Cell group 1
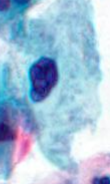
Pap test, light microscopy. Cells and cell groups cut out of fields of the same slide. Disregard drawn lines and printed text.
Interpretation: ASC-US.
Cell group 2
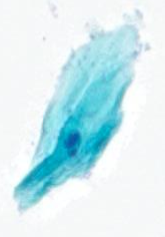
The finding here is superficial squamous cell(s).
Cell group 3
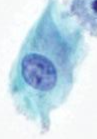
ASC-US. Category: epithelial cell abnormality, squamous.
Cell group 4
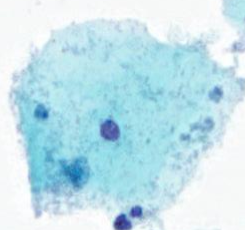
The finding here is superficial squamous cell(s).
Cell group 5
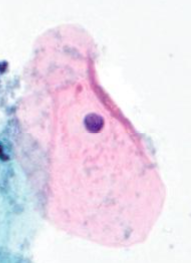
The finding here is superficial squamous cell(s).
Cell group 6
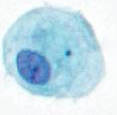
Parabasal cell(s).